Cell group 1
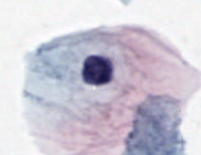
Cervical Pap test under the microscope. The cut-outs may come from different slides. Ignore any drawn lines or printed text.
{"finding": "superficial squamous cell(s)", "category": "normal cellular component"}
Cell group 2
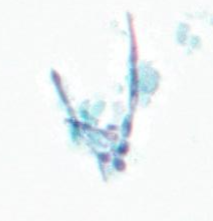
{"finding": "Candida spp.", "category": "organism"}
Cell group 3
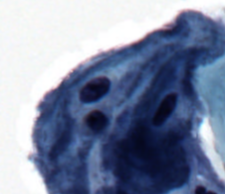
{"finding": "superficial squamous cell(s)", "category": "normal cellular component"}
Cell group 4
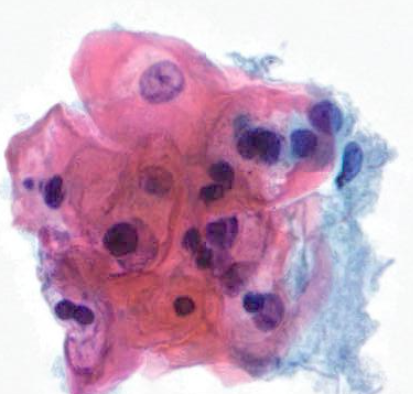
{"finding": "LSIL", "category": "epithelial cell abnormality, squamous"}
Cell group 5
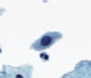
{"finding": "parabasal cell(s)", "category": "normal cellular component"}